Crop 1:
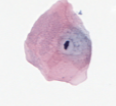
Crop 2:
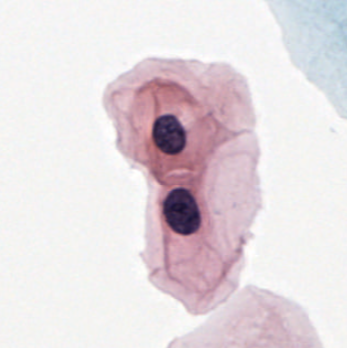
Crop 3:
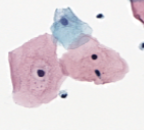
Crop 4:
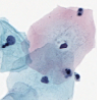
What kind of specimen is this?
Gynecologic cytology (Pap test).
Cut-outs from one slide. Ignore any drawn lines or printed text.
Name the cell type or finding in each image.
Crop 1: superficial squamous cell(s)
Crop 2: superficial squamous cell(s)
Crop 3: superficial squamous cell(s)
Crop 4: superficial squamous cell(s)